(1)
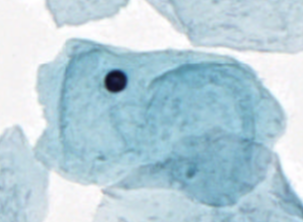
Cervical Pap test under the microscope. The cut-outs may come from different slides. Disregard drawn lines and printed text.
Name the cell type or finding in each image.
Read as superficial squamous cell(s).
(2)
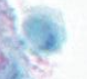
Read as Trichomonas vaginalis.
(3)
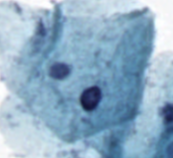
This shows superficial squamous cell(s).
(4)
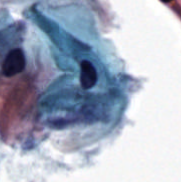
Interpretation: intermediate squamous cell(s).
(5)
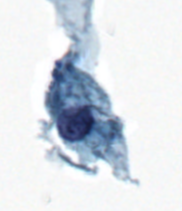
Seen here: intermediate squamous cell(s) (category: normal cellular component).
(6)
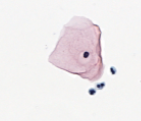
Seen here: superficial squamous cell(s) (category: normal cellular component).